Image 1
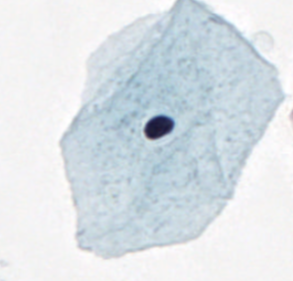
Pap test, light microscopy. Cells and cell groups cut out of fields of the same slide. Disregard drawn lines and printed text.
Finding: superficial squamous cell(s)
Category: normal cellular component
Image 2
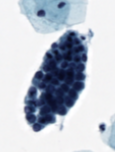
Finding: endocervical glandular cell(s)
Category: normal cellular component
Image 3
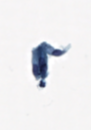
Finding: endocervical glandular cell(s)
Category: normal cellular component
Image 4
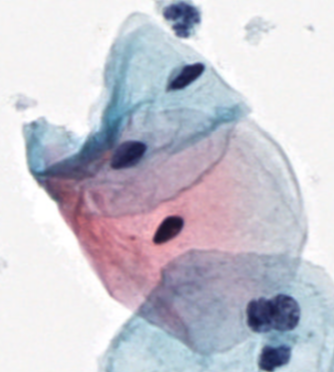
Finding: superficial squamous cell(s)
Category: normal cellular component
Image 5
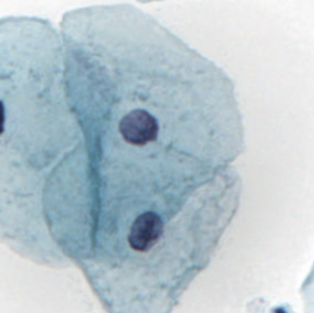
Finding: intermediate squamous cell(s)
Category: normal cellular component
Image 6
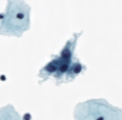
Finding: endocervical glandular cell(s)
Category: normal cellular component